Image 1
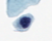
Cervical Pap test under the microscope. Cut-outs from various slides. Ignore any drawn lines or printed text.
Finding: ASC-H
Category: epithelial cell abnormality, squamous
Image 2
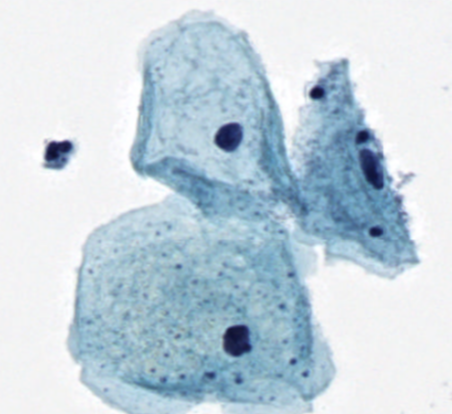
Finding: superficial squamous cell(s)
Category: normal cellular component
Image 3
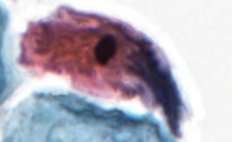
Finding: ASC-US
Category: epithelial cell abnormality, squamous
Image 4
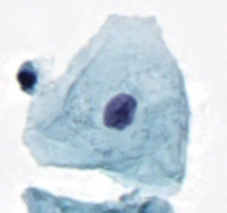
Finding: intermediate squamous cell(s)
Category: normal cellular component
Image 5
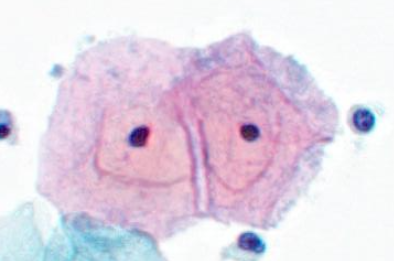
Finding: superficial squamous cell(s)
Category: normal cellular component